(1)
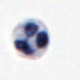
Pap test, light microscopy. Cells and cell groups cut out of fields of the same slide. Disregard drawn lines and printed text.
Interpretation: neutrophil(s).
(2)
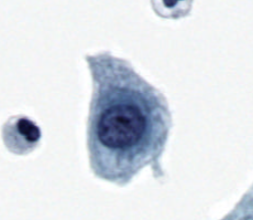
The finding here is parabasal cell(s).
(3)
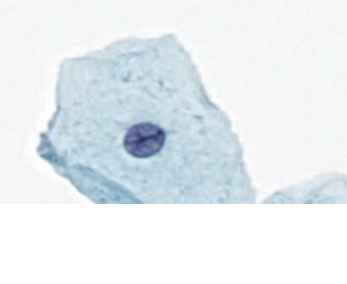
Seen here: intermediate squamous cell(s) (category: normal cellular component).
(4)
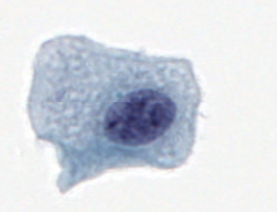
ASC-US. Category: epithelial cell abnormality, squamous.
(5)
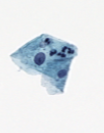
The finding here is intermediate squamous cell(s).
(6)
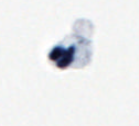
Read as neutrophil(s).